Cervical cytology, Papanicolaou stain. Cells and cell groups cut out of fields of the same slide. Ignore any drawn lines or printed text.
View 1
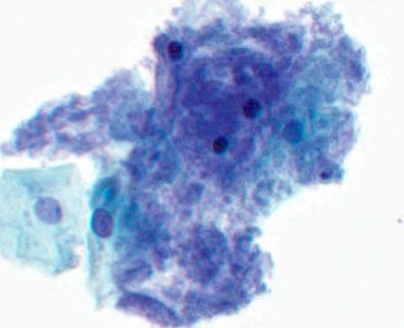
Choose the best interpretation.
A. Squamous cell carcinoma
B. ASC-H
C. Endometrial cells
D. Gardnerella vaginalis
D. Gardnerella vaginalis
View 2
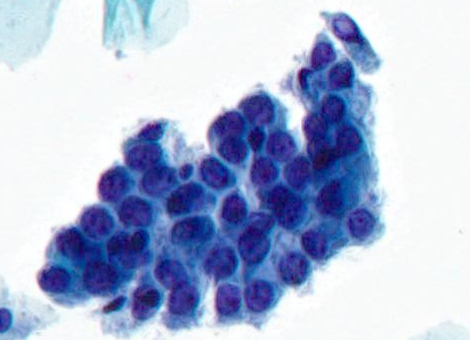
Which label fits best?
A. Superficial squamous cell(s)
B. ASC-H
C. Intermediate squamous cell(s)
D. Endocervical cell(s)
D. Endocervical cell(s)